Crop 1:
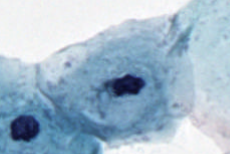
Cervical Pap test under the microscope.
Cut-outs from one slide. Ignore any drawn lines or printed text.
Finding: intermediate squamous cell(s)
Category: normal cellular component
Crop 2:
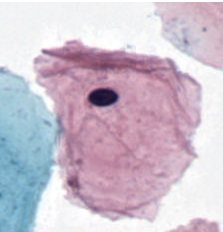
Finding: superficial squamous cell(s)
Category: normal cellular component
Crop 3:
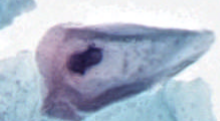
Finding: intermediate squamous cell(s)
Category: normal cellular component
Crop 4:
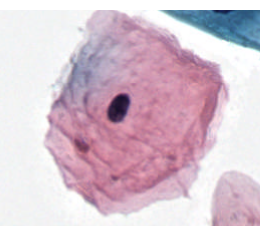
Finding: superficial squamous cell(s)
Category: normal cellular component
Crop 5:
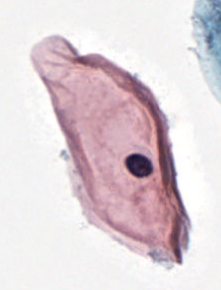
Finding: superficial squamous cell(s)
Category: normal cellular component
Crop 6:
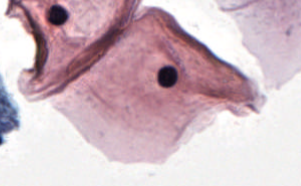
Finding: superficial squamous cell(s)
Category: normal cellular component
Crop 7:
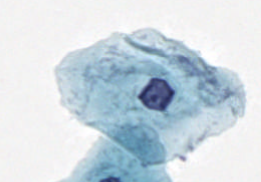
Finding: intermediate squamous cell(s)
Category: normal cellular component
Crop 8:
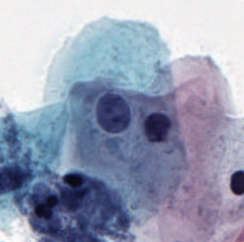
Finding: intermediate squamous cell(s)
Category: normal cellular component